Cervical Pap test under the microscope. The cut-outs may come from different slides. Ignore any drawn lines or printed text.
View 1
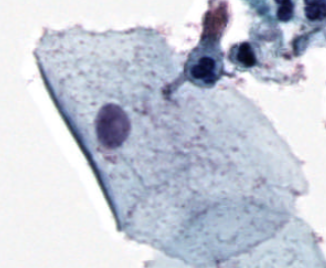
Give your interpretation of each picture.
Read as intermediate squamous cell(s).
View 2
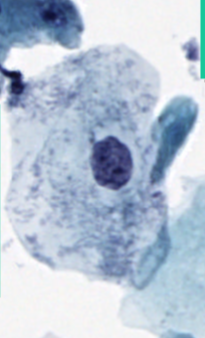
Intermediate squamous cell(s). Category: normal cellular component.
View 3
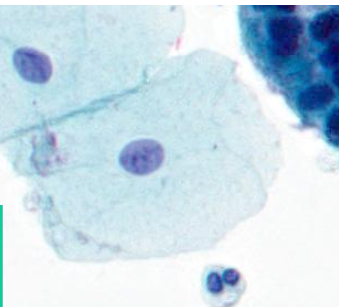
Intermediate squamous cell(s).
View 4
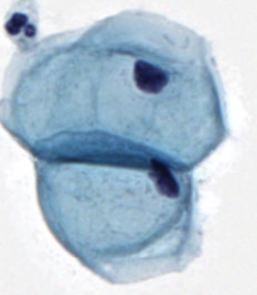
Superficial squamous cell(s).
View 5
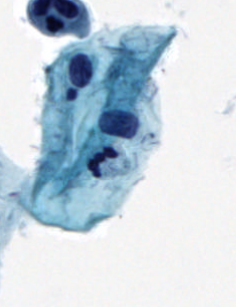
Read as squamous cell(s) with repair.
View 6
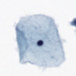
Superficial squamous cell(s).
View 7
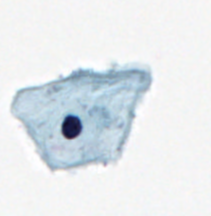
Read as intermediate squamous cell(s).
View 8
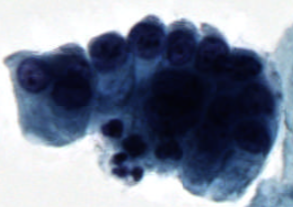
Read as endocervical cell(s).